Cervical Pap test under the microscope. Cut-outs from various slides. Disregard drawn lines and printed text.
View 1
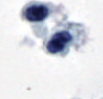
Interpretation: neutrophil(s).
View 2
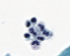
Read as neutrophil(s).
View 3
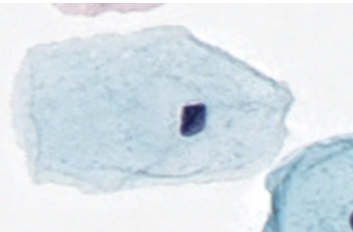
Intermediate squamous cell(s). Category: normal cellular component.
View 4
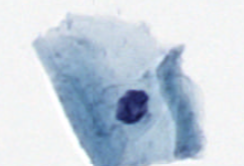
Interpretation: superficial squamous cell(s).
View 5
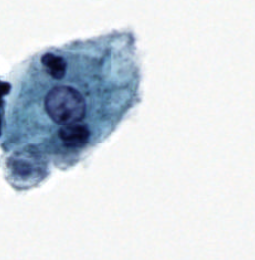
Squamous cell(s) with repair. Category: non-neoplastic finding.
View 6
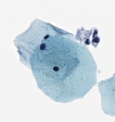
Intermediate squamous cell(s). Category: normal cellular component.